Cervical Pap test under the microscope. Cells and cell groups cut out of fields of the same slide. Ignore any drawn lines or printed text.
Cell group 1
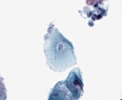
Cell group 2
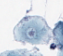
Cell group 1: squamous cell(s) with a perinuclear halo
Cell group 2: squamous cell(s) with a perinuclear halo